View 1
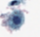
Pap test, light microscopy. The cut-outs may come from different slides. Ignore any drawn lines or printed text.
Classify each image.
Seen here: basal cell(s) (category: normal cellular component).
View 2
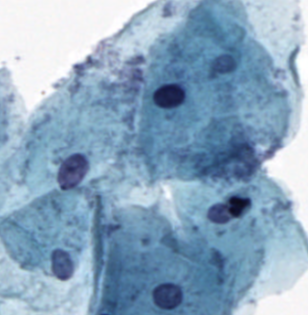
Gardnerella vaginalis. Category: organism.
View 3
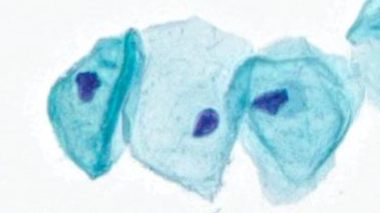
Read as intermediate squamous cell(s).
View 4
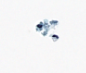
This shows polymorphonuclear neutrophil(s).